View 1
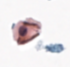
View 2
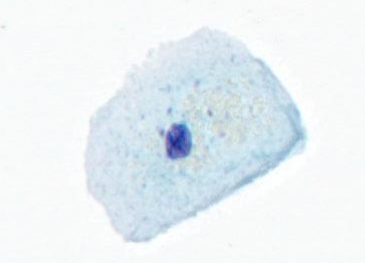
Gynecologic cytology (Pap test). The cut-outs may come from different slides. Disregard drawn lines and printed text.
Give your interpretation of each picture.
View 1: keratotic change
View 2: intermediate squamous cell(s)